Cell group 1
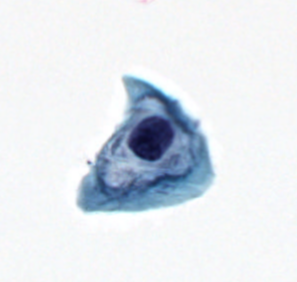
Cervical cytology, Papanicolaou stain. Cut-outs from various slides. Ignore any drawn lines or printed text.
Finding: low-grade squamous intraepithelial lesion (LSIL)
Category: epithelial cell abnormality, squamous
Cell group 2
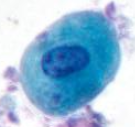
Finding: ASC-H
Category: epithelial cell abnormality, squamous
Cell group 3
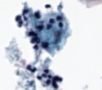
Finding: polymorphonuclear neutrophil(s)